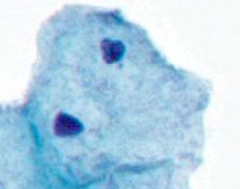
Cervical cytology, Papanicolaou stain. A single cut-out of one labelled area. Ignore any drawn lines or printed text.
Finding: superficial squamous cell(s)
Category: normal cellular component